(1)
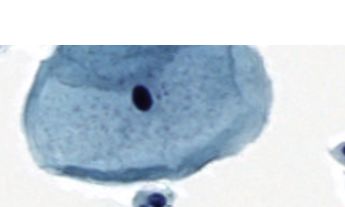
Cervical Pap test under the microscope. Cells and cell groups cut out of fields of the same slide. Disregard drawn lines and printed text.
Finding: superficial squamous cell(s)
Category: normal cellular component
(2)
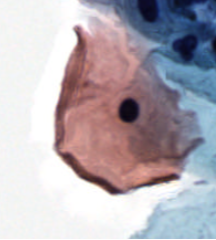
Finding: superficial squamous cell(s)
Category: normal cellular component
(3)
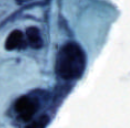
Finding: squamous cell(s) with repair
Category: non-neoplastic finding
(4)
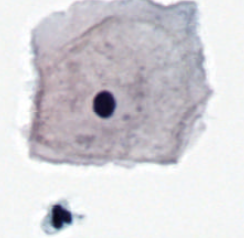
Finding: superficial squamous cell(s)
Category: normal cellular component
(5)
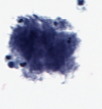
Finding: bacteria morphologically consistent with Actinomyces spp.
Category: organism